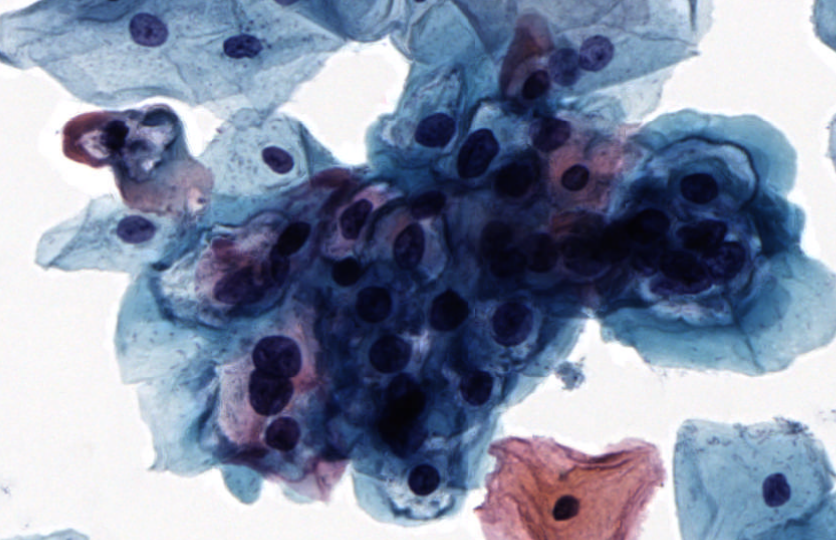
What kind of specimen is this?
Cervical cytology, Papanicolaou stain.
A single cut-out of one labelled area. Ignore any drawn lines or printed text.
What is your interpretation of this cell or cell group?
Low-grade squamous intraepithelial lesion (LSIL). Category: epithelial cell abnormality, squamous.